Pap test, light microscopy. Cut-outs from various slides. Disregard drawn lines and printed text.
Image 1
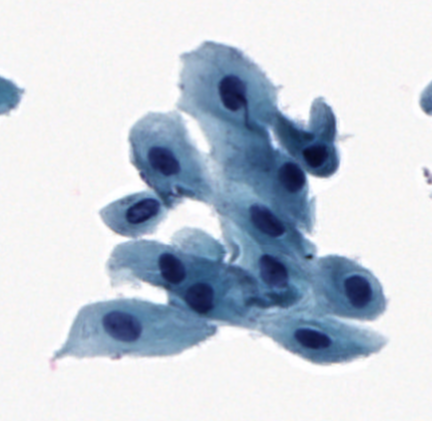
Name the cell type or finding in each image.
Read as squamous metaplasia.
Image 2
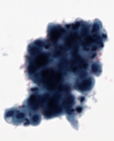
This shows parabasal cell(s).
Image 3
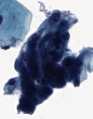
Read as ASC-H.
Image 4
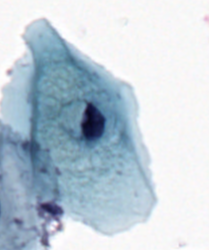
Superficial squamous cell(s). Category: normal cellular component.
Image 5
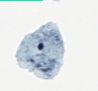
Seen here: superficial squamous cell(s) (category: normal cellular component).